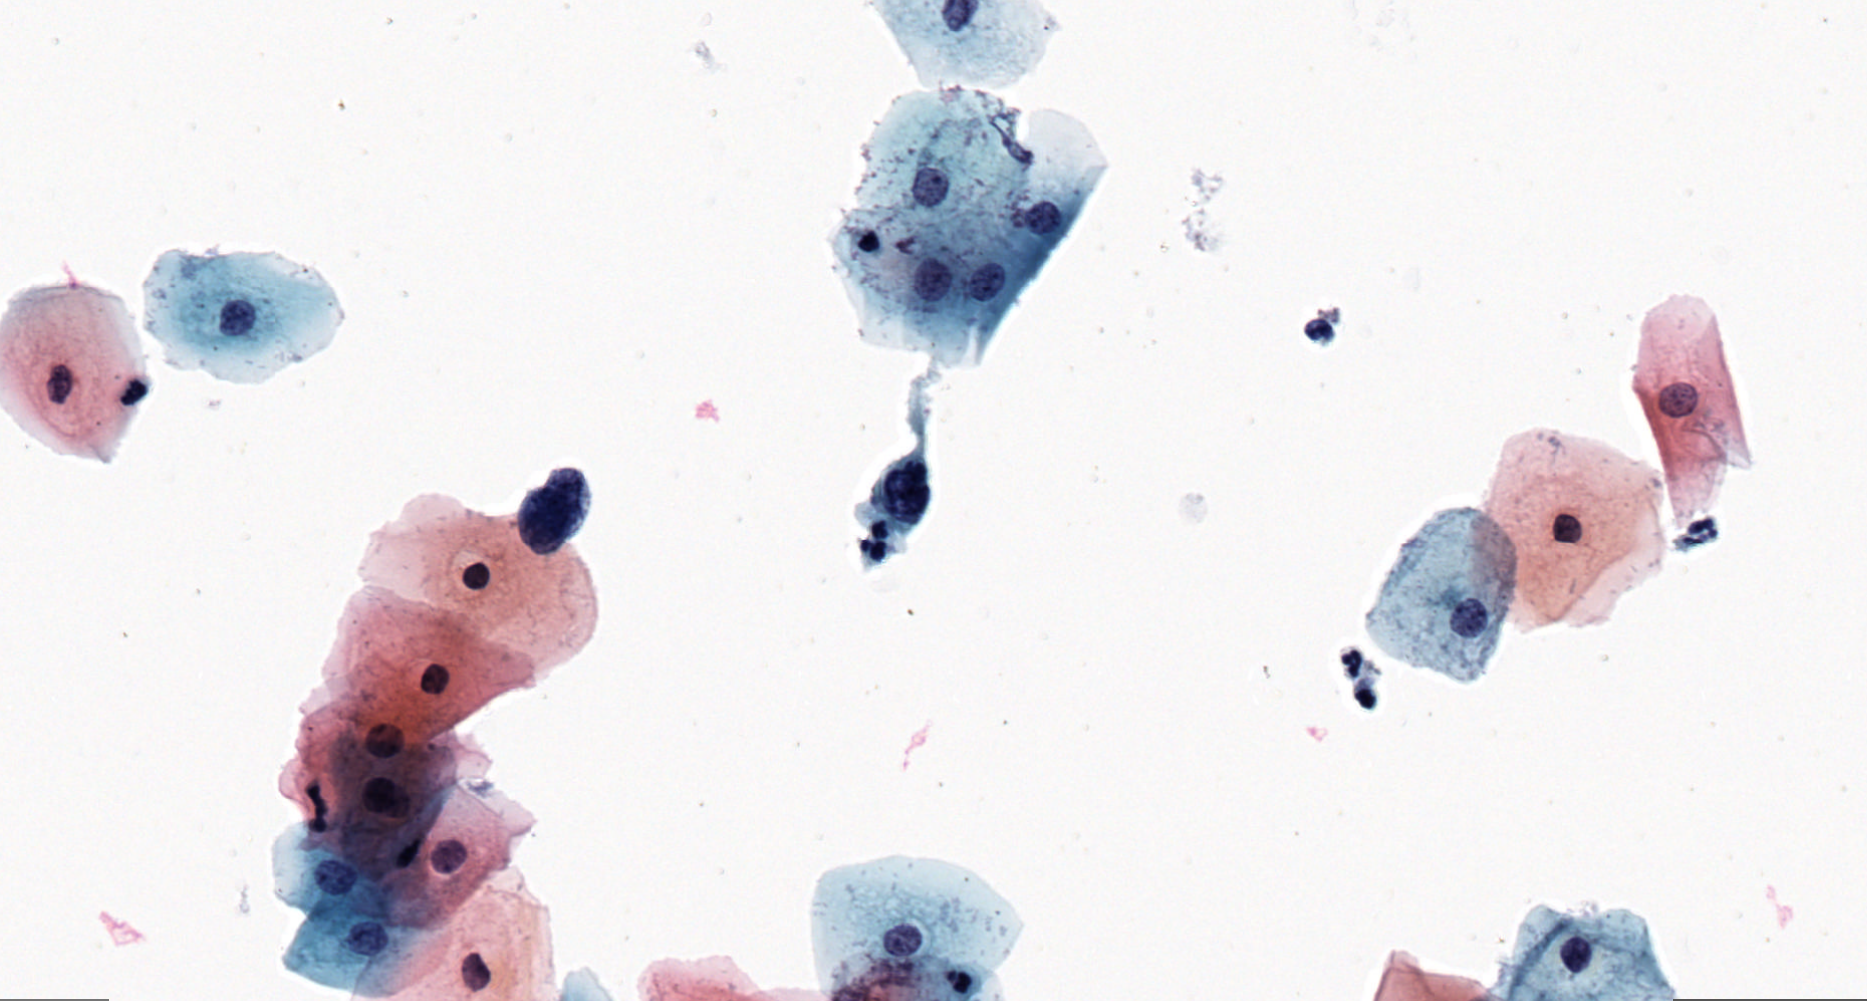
Gynecologic cytology (Pap test).
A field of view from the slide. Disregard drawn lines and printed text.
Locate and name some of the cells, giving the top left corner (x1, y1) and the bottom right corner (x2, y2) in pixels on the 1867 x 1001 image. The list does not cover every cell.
Superficial squamous cell(s) at x1=275, y1=485, x2=629, y2=778
Superficial squamous cell(s) at x1=1460, y1=393, x2=1694, y2=642